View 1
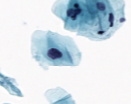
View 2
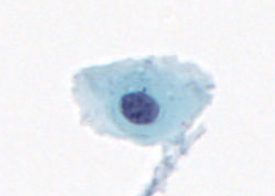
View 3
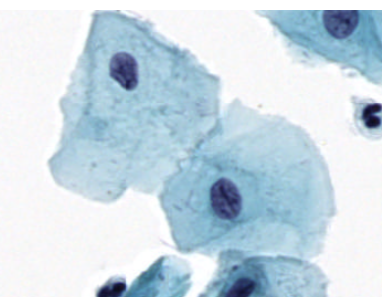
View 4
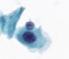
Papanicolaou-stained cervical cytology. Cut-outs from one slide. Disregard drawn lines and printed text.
View 1: atypical squamous cells of undetermined significance (ASC-US)
View 2: parabasal cell(s)
View 3: intermediate squamous cell(s)
View 4: atypical squamous cells of undetermined significance (ASC-US)